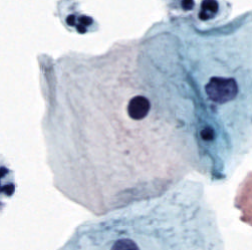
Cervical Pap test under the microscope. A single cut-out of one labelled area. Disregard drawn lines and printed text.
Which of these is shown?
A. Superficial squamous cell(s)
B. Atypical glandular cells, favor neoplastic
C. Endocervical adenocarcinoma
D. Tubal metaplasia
A. Superficial squamous cell(s)